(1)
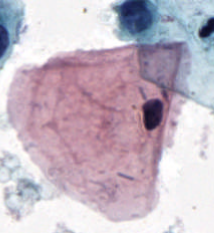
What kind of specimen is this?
Cervical Pap test under the microscope.
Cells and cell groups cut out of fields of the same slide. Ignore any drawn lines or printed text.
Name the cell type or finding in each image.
Read as superficial squamous cell(s).
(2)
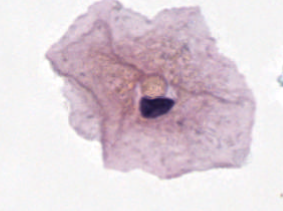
Superficial squamous cell(s).
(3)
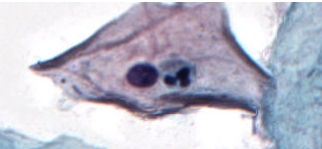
Intermediate squamous cell(s).